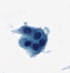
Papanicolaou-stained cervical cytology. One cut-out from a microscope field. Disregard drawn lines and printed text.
Interpretation: squamous metaplasia.